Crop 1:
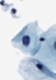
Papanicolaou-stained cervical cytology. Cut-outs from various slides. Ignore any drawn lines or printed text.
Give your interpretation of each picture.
This shows ASC-US.
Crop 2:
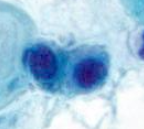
The finding here is squamous metaplasia.
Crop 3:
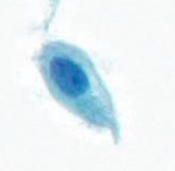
Interpretation: squamous metaplasia.
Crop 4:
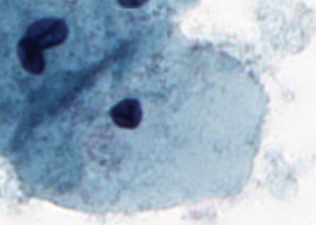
Superficial squamous cell(s).
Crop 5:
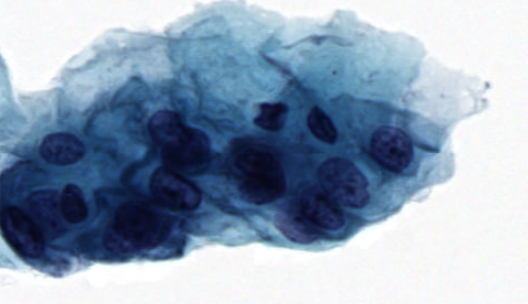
Low-grade squamous intraepithelial lesion (LSIL).